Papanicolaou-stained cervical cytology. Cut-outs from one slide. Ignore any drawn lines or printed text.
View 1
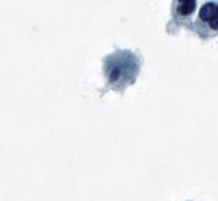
Seen here: Trichomonas vaginalis (category: organism).
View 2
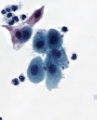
Seen here: squamous metaplasia (category: non-neoplastic finding).
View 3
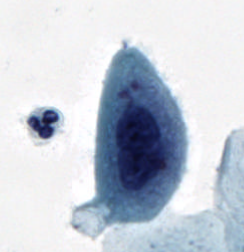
The finding here is squamous metaplasia.
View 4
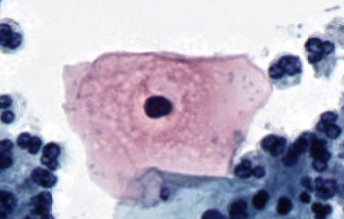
Superficial squamous cell(s). Category: normal cellular component.
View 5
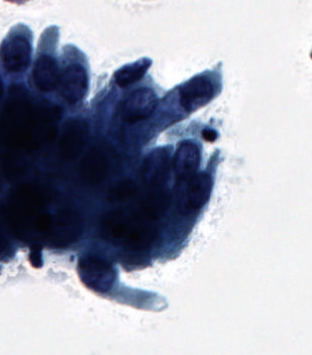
Seen here: endocervical cell(s) (category: normal cellular component).
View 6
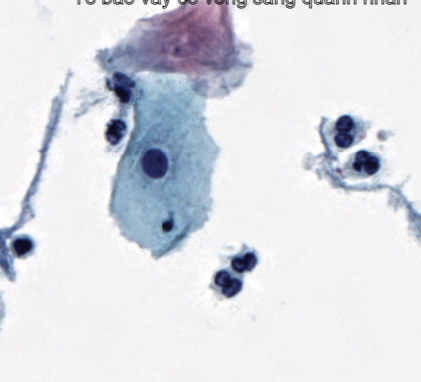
Interpretation: intermediate squamous cell(s).
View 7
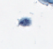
This shows Trichomonas vaginalis.
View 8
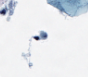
Interpretation: Trichomonas vaginalis.